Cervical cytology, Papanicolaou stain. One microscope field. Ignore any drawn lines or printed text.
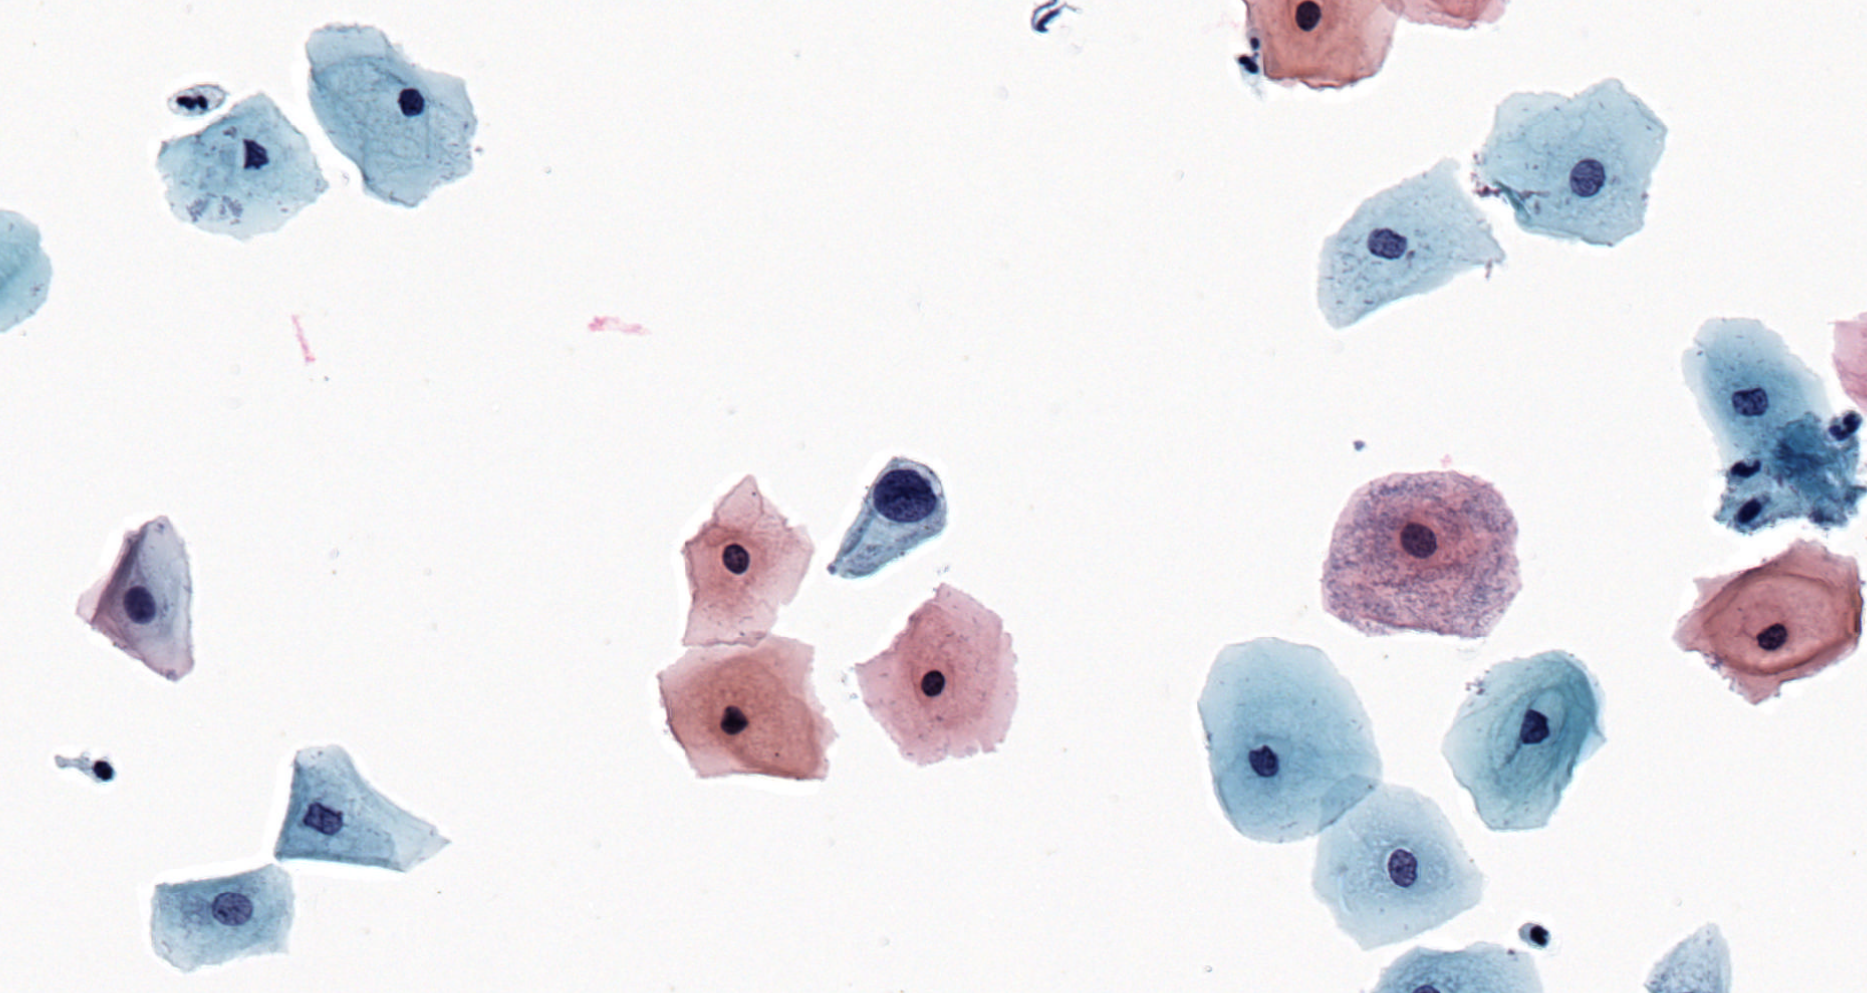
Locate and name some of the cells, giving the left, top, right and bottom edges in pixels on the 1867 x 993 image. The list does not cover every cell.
Superficial squamous cell(s) at left=97, top=14, right=557, bottom=290
Superficial squamous cell(s) at left=606, top=460, right=857, bottom=812
High-grade squamous intraepithelial lesion (HSIL) at left=806, top=426, right=997, bottom=598
Superficial squamous cell(s) at left=851, top=572, right=1042, bottom=792
Intermediate squamous cell(s) at left=1302, top=759, right=1517, bottom=967
Superficial squamous cell(s) at left=1656, top=516, right=1867, bottom=712